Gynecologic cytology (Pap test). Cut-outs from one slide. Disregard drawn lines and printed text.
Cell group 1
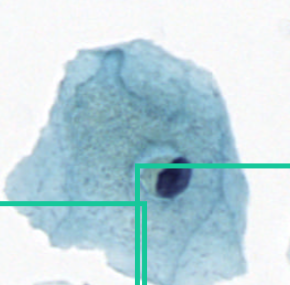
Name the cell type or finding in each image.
Seen here: intermediate squamous cell(s) (category: normal cellular component).
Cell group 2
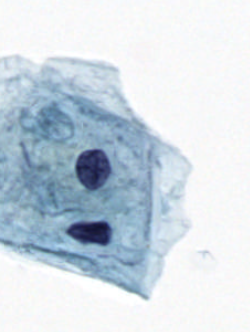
The finding here is intermediate squamous cell(s).
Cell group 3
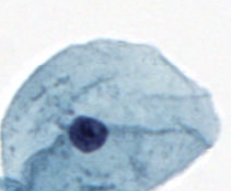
The finding here is intermediate squamous cell(s).
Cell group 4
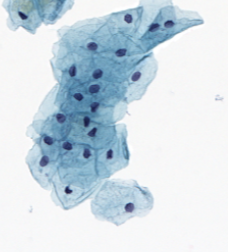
Interpretation: intermediate squamous cell(s).
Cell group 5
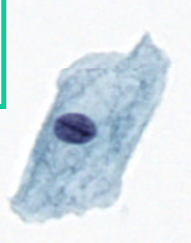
Seen here: intermediate squamous cell(s) (category: normal cellular component).